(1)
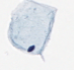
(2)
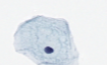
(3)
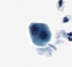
Papanicolaou-stained cervical cytology.
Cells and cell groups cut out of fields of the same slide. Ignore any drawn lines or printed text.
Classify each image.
Image 1: superficial squamous cell(s)
Image 2: superficial squamous cell(s)
Image 3: squamous metaplasia